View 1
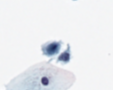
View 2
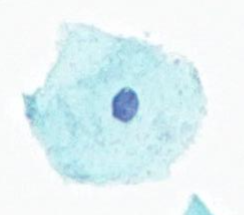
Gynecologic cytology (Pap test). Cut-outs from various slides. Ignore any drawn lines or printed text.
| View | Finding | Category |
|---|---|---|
| 1 | Trichomonas vaginalis | organism |
| 2 | intermediate squamous cell(s) | normal cellular component |